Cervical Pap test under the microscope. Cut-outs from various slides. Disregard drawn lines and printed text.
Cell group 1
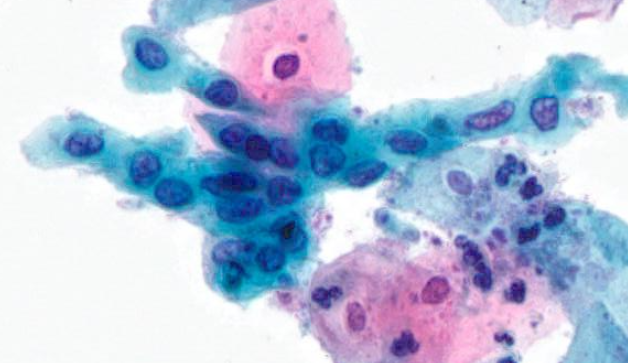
Read as squamous metaplasia.
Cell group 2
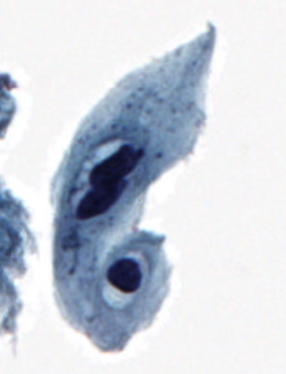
Read as LSIL.